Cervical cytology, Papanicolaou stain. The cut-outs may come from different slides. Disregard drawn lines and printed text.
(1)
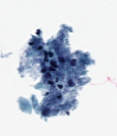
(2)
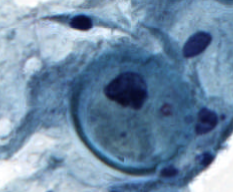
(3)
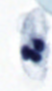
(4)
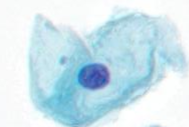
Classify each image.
Image 1: polymorphonuclear neutrophil(s)
Image 2: intermediate squamous cell(s)
Image 3: polymorphonuclear neutrophil(s)
Image 4: intermediate squamous cell(s)